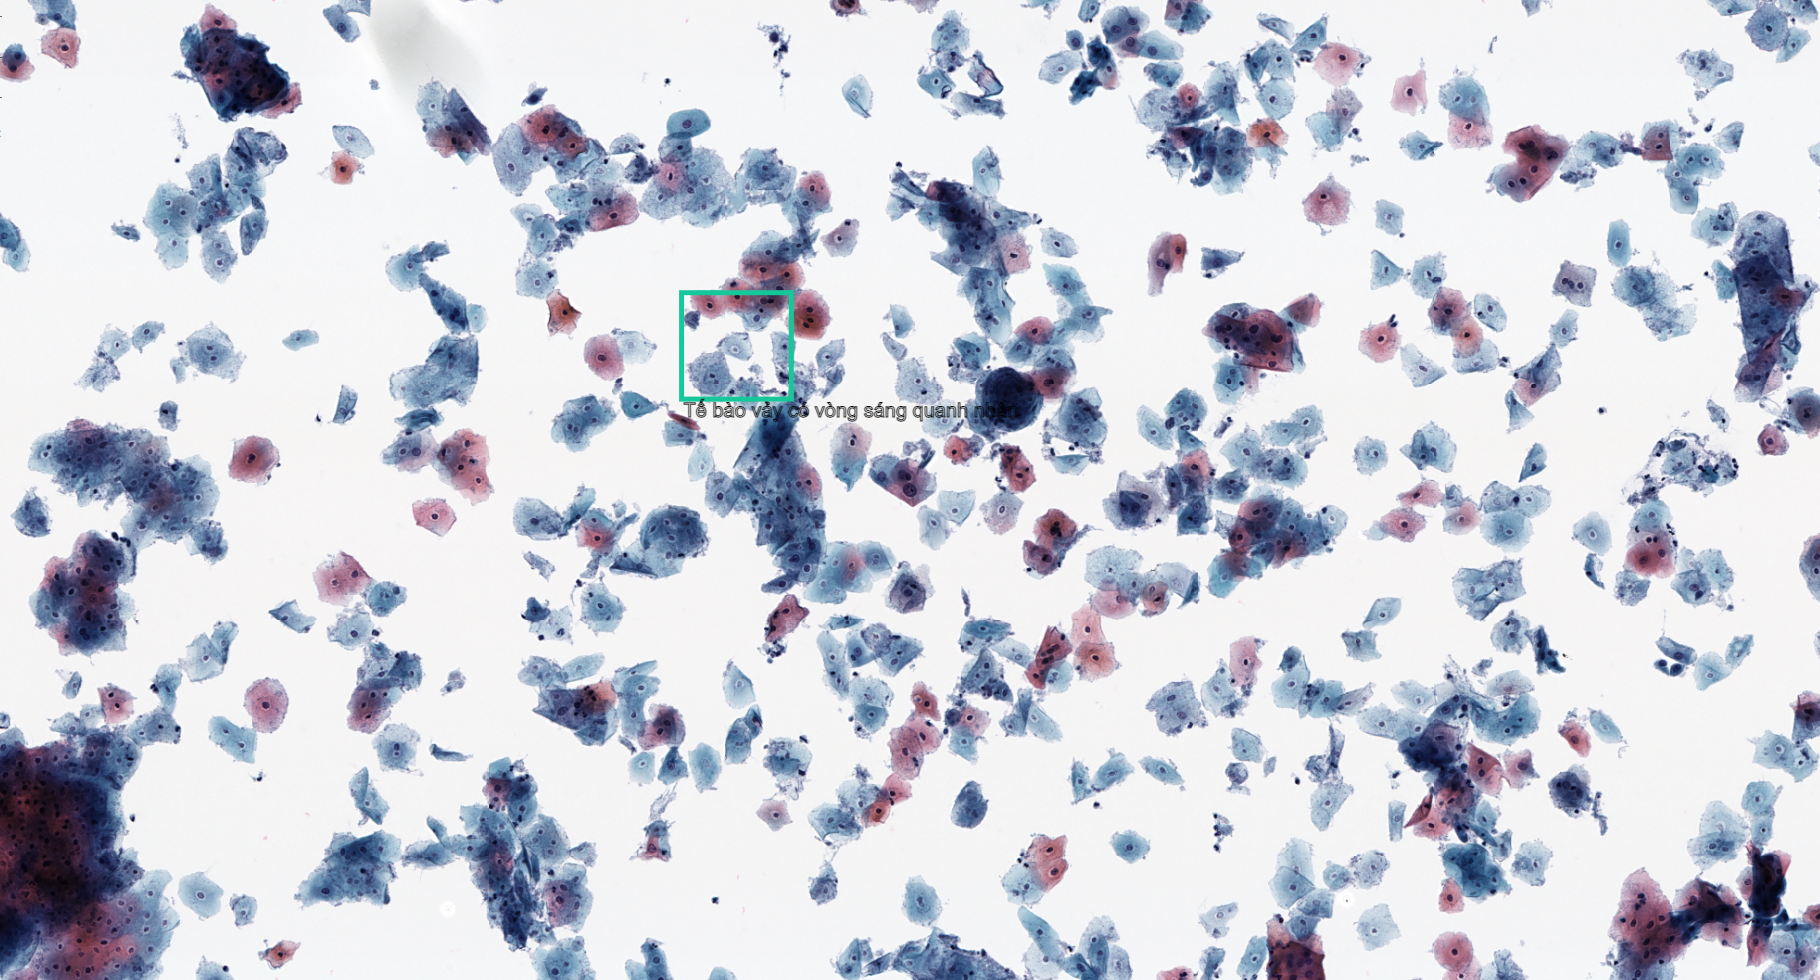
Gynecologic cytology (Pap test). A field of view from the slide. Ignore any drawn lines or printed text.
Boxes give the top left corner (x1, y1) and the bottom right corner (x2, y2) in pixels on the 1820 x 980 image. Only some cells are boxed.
- x1=680, y1=637, x2=802, y2=737: squamous cell(s) with a perinuclear halo
- x1=682, y1=293, x2=791, y2=399: squamous cell(s) with a perinuclear halo
- x1=788, y1=180, x2=907, y2=290: squamous cell(s) with a perinuclear halo
- x1=840, y1=435, x2=969, y2=543: atypical squamous cells of undetermined significance (ASC-US)
- x1=968, y1=796, x2=1138, y2=933: squamous cell(s) with a perinuclear halo
- x1=1320, y1=402, x2=1420, y2=504: squamous cell(s) with a perinuclear halo